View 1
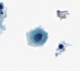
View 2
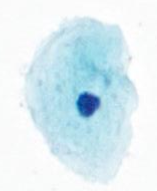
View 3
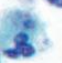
Cervical Pap test under the microscope.
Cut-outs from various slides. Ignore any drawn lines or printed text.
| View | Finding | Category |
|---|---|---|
| 1 | parabasal cell(s) | normal cellular component |
| 2 | intermediate squamous cell(s) | normal cellular component |
| 3 | Trichomonas vaginalis | organism |